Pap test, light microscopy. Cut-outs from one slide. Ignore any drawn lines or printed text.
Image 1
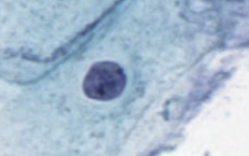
The finding here is intermediate squamous cell(s).
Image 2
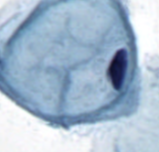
Interpretation: superficial squamous cell(s).
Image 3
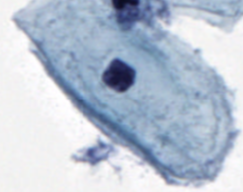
Read as superficial squamous cell(s).
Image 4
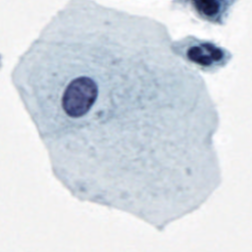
Intermediate squamous cell(s).
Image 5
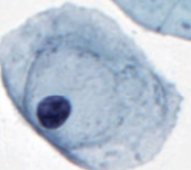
Seen here: intermediate squamous cell(s) (category: normal cellular component).
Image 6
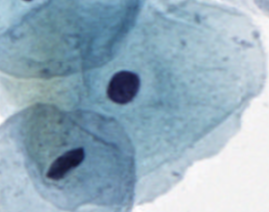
This shows intermediate squamous cell(s).